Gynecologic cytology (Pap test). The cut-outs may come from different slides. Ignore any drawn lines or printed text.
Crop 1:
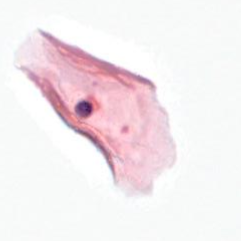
Superficial squamous cell(s). Category: normal cellular component.
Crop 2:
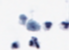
Trichomonas vaginalis.